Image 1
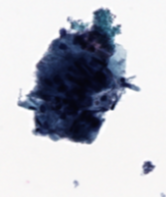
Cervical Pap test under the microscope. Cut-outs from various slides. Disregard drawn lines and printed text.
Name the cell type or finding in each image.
Interpretation: endocervical glandular cell(s).
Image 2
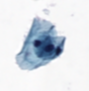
The finding here is intermediate squamous cell(s).
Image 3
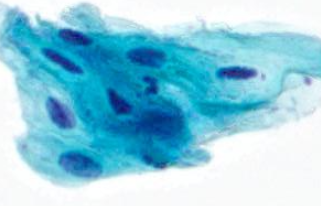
The finding here is squamous metaplasia.
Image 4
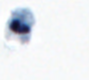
Read as neutrophil(s).
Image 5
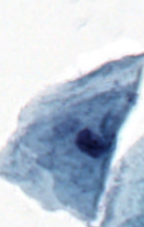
Seen here: intermediate squamous cell(s) (category: normal cellular component).
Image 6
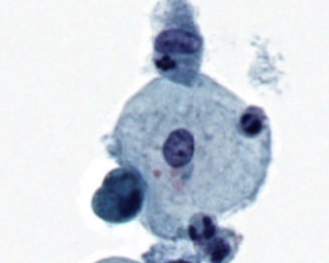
Intermediate squamous cell(s). Category: normal cellular component.
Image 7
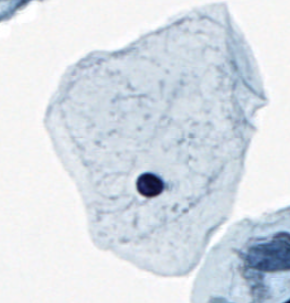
Seen here: superficial squamous cell(s) (category: normal cellular component).
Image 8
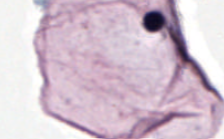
Seen here: superficial squamous cell(s) (category: normal cellular component).